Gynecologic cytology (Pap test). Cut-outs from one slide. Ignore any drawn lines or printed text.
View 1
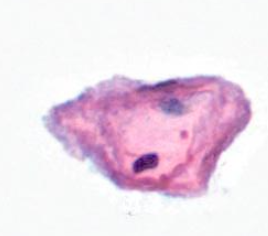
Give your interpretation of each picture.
Read as superficial squamous cell(s).
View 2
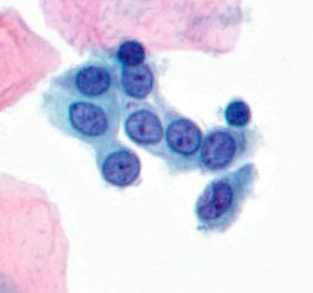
Squamous metaplasia.